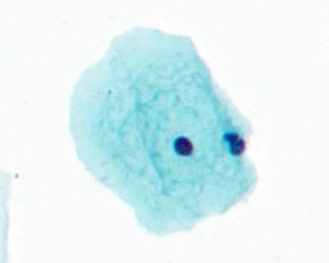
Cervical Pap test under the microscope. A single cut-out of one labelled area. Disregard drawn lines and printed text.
Interpretation: superficial squamous cell(s).